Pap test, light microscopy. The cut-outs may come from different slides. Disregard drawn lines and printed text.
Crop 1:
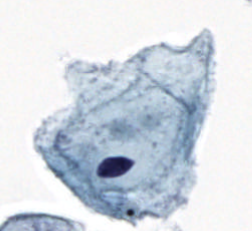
This shows superficial squamous cell(s).
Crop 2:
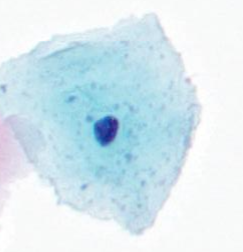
Intermediate squamous cell(s). Category: normal cellular component.
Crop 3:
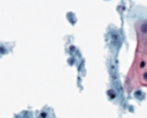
Seen here: Trichomonas vaginalis (category: organism).
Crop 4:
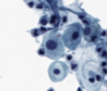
Read as squamous metaplasia.